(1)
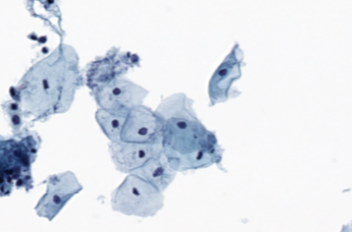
Papanicolaou-stained cervical cytology.
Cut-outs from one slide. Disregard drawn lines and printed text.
The finding here is superficial squamous cell(s).
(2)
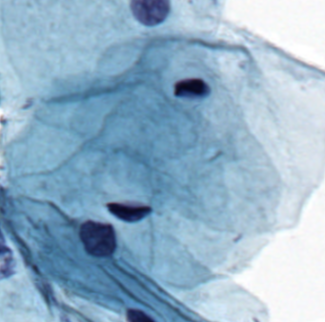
Read as intermediate squamous cell(s).
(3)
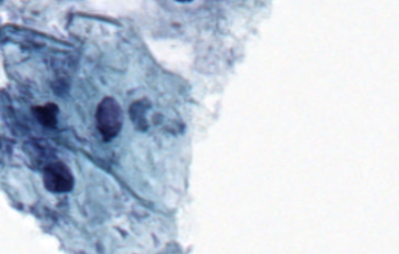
The finding here is squamous cell(s) with repair.
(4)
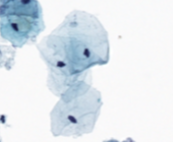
This shows superficial squamous cell(s).